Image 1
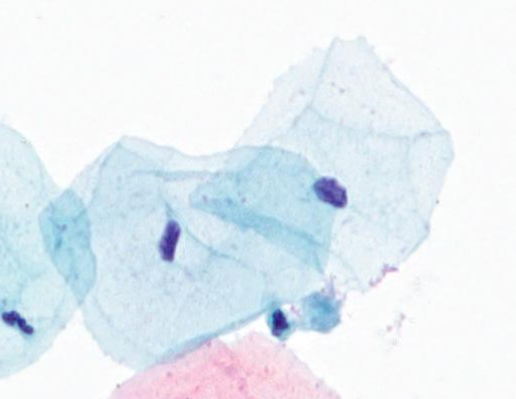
Papanicolaou-stained cervical cytology.
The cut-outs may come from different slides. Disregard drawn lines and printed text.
Finding: intermediate squamous cell(s)
Category: normal cellular component
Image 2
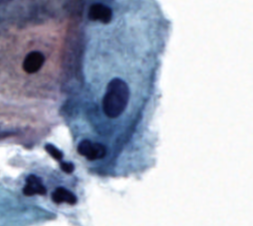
Finding: intermediate squamous cell(s)
Category: normal cellular component
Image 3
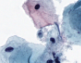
Finding: Trichomonas vaginalis
Category: organism
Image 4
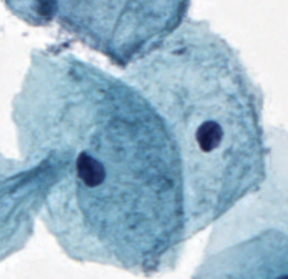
Finding: intermediate squamous cell(s)
Category: normal cellular component
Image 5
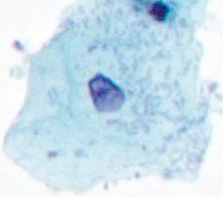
Finding: Gardnerella vaginalis (shift in flora suggestive of bacterial vaginosis)
Category: organism